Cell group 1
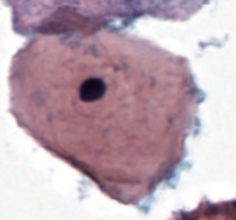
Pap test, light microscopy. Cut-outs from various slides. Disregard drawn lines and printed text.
Finding: superficial squamous cell(s)
Category: normal cellular component
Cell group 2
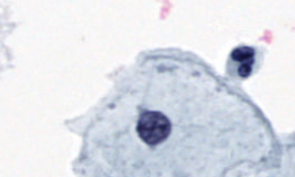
Finding: intermediate squamous cell(s)
Category: normal cellular component
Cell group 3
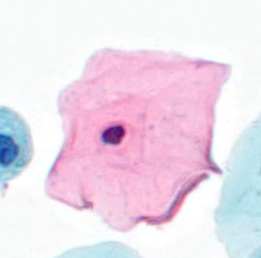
Finding: superficial squamous cell(s)
Category: normal cellular component
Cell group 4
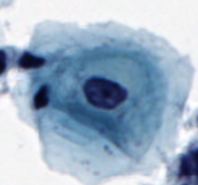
Finding: intermediate squamous cell(s)
Category: normal cellular component
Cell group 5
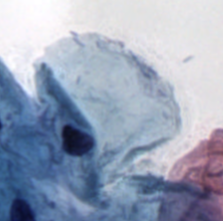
Finding: intermediate squamous cell(s)
Category: normal cellular component
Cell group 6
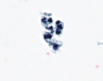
Finding: polymorphonuclear neutrophil(s)